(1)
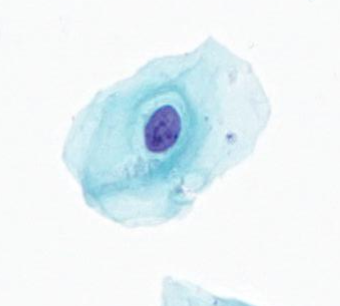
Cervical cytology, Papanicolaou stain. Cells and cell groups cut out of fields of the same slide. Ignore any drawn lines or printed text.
Read as squamous cell(s) with a perinuclear halo.
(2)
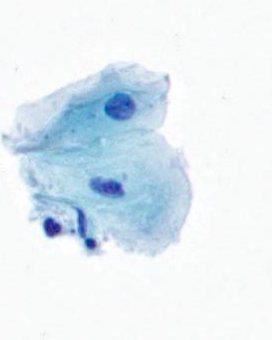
The finding here is intermediate squamous cell(s).
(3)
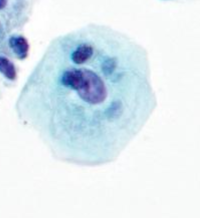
Interpretation: squamous cell(s) with a perinuclear halo.
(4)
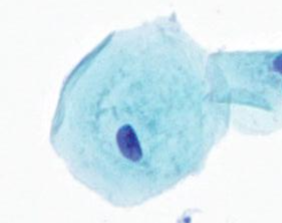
Intermediate squamous cell(s). Category: normal cellular component.
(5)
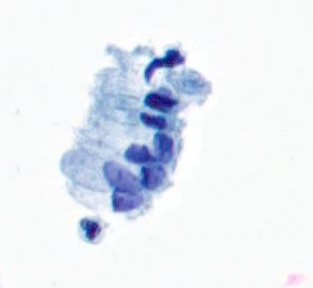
Interpretation: endocervical glandular cell(s).